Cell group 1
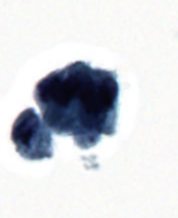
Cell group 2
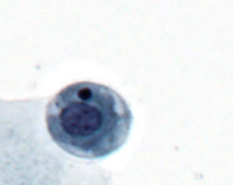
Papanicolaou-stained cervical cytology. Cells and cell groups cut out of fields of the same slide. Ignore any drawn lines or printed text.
Cell group 1: endocervical glandular cell(s)
Cell group 2: parabasal cell(s)